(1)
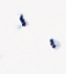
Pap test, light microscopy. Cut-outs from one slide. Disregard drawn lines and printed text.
The finding here is polymorphonuclear neutrophil(s).
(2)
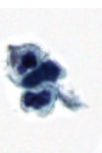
The finding here is polymorphonuclear neutrophil(s).
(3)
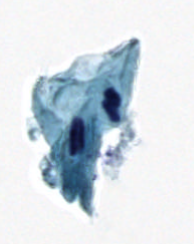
The finding here is intermediate squamous cell(s).